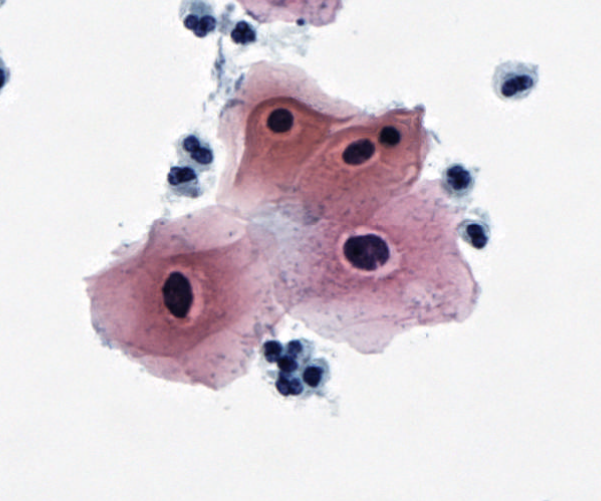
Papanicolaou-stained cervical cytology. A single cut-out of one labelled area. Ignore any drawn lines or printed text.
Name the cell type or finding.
Interpretation: squamous cell(s) with a perinuclear halo.